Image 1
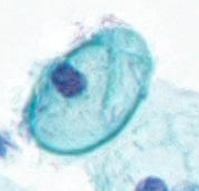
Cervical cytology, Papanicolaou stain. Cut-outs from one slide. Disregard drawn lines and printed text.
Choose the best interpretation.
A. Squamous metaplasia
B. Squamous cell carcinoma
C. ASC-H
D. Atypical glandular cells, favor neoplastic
A. Squamous metaplasia
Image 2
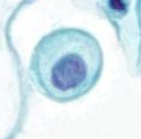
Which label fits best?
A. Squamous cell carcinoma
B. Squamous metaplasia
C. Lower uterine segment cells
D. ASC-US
B. Squamous metaplasia
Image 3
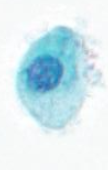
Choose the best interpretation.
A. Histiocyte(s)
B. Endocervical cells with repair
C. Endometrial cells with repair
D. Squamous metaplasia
D. Squamous metaplasia